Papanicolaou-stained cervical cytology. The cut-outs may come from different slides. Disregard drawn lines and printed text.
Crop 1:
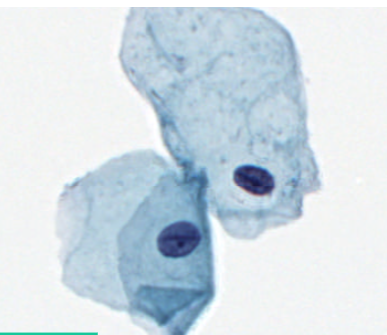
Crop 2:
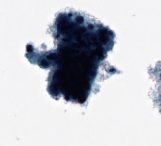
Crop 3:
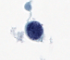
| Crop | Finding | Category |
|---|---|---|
| 1 | intermediate squamous cell(s) | normal cellular component |
| 2 | atypical glandular cells, favor neoplastic (AGC-FN) | epithelial cell abnormality, glandular |
| 3 | HSIL | epithelial cell abnormality, squamous |